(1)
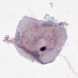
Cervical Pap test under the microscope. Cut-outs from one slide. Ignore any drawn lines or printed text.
Superficial squamous cell(s). Category: normal cellular component.
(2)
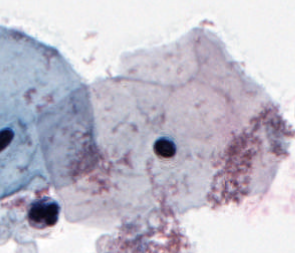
This shows superficial squamous cell(s).
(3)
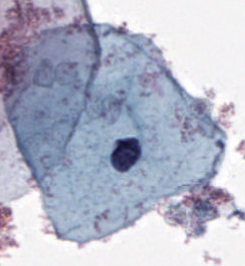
Interpretation: intermediate squamous cell(s).
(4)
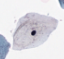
Superficial squamous cell(s).
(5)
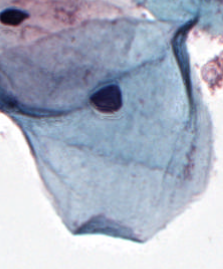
Read as intermediate squamous cell(s).
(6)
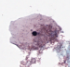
Superficial squamous cell(s). Category: normal cellular component.